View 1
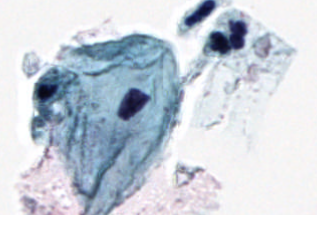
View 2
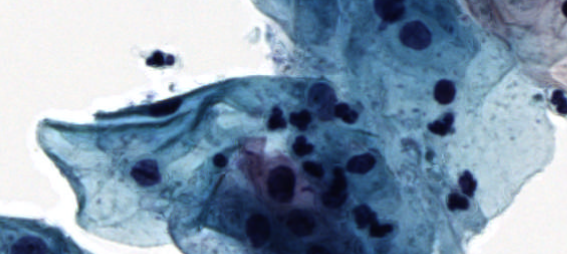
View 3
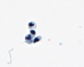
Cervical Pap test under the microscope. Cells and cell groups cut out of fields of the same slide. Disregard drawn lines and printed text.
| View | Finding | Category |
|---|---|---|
| 1 | intermediate squamous cell(s) | normal cellular component |
| 2 | intermediate squamous cell(s) | normal cellular component |
| 3 | polymorphonuclear neutrophil(s) | - |